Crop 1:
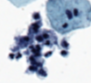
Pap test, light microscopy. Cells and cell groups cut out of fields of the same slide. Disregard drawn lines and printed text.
Interpretation: neutrophil(s).
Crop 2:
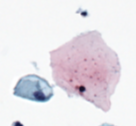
The finding here is superficial squamous cell(s).